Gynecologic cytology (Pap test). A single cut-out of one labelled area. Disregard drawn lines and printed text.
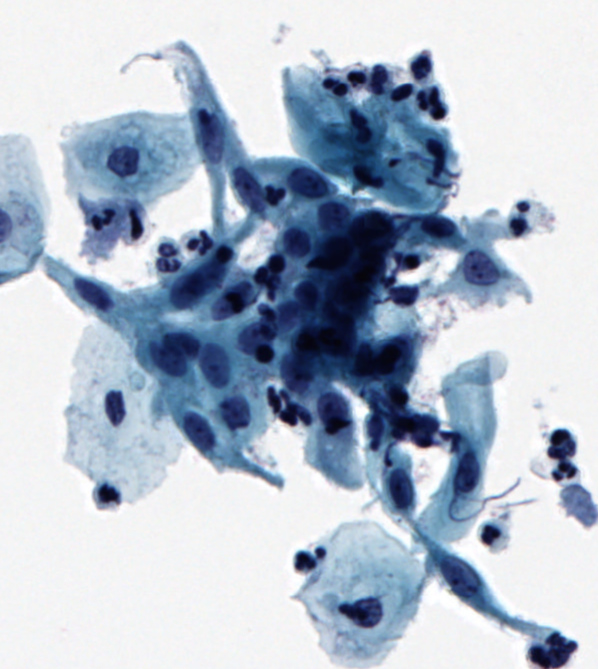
{"finding": "endocervical cell(s)", "category": "normal cellular component"}